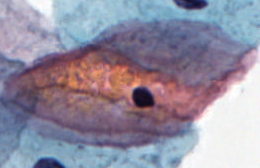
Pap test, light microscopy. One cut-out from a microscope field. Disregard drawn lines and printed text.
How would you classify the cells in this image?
This shows superficial squamous cell(s).